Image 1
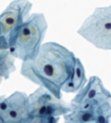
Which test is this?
Cervical Pap test under the microscope.
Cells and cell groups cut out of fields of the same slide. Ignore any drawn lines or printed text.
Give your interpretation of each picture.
Seen here: intermediate squamous cell(s) (category: normal cellular component).
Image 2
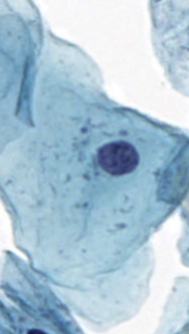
Intermediate squamous cell(s). Category: normal cellular component.
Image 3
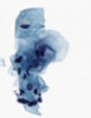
Low-grade squamous intraepithelial lesion (LSIL). Category: epithelial cell abnormality, squamous.
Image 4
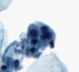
Interpretation: squamous metaplasia.